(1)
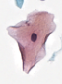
Pap test, light microscopy.
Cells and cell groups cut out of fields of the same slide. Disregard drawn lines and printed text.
{"finding": "superficial squamous cell(s)", "category": "normal cellular component"}
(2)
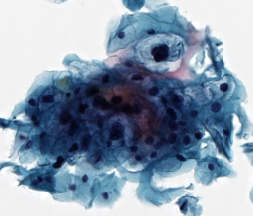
{"finding": "LSIL", "category": "epithelial cell abnormality, squamous"}